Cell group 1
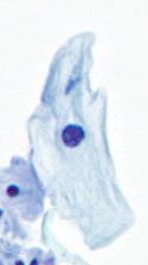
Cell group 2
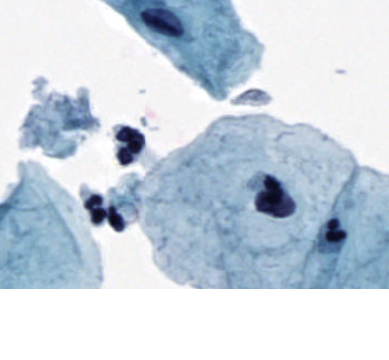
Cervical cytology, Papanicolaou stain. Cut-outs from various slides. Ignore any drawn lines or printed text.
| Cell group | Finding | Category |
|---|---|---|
| 1 | intermediate squamous cell(s) | normal cellular component |
| 2 | intermediate squamous cell(s) | normal cellular component |